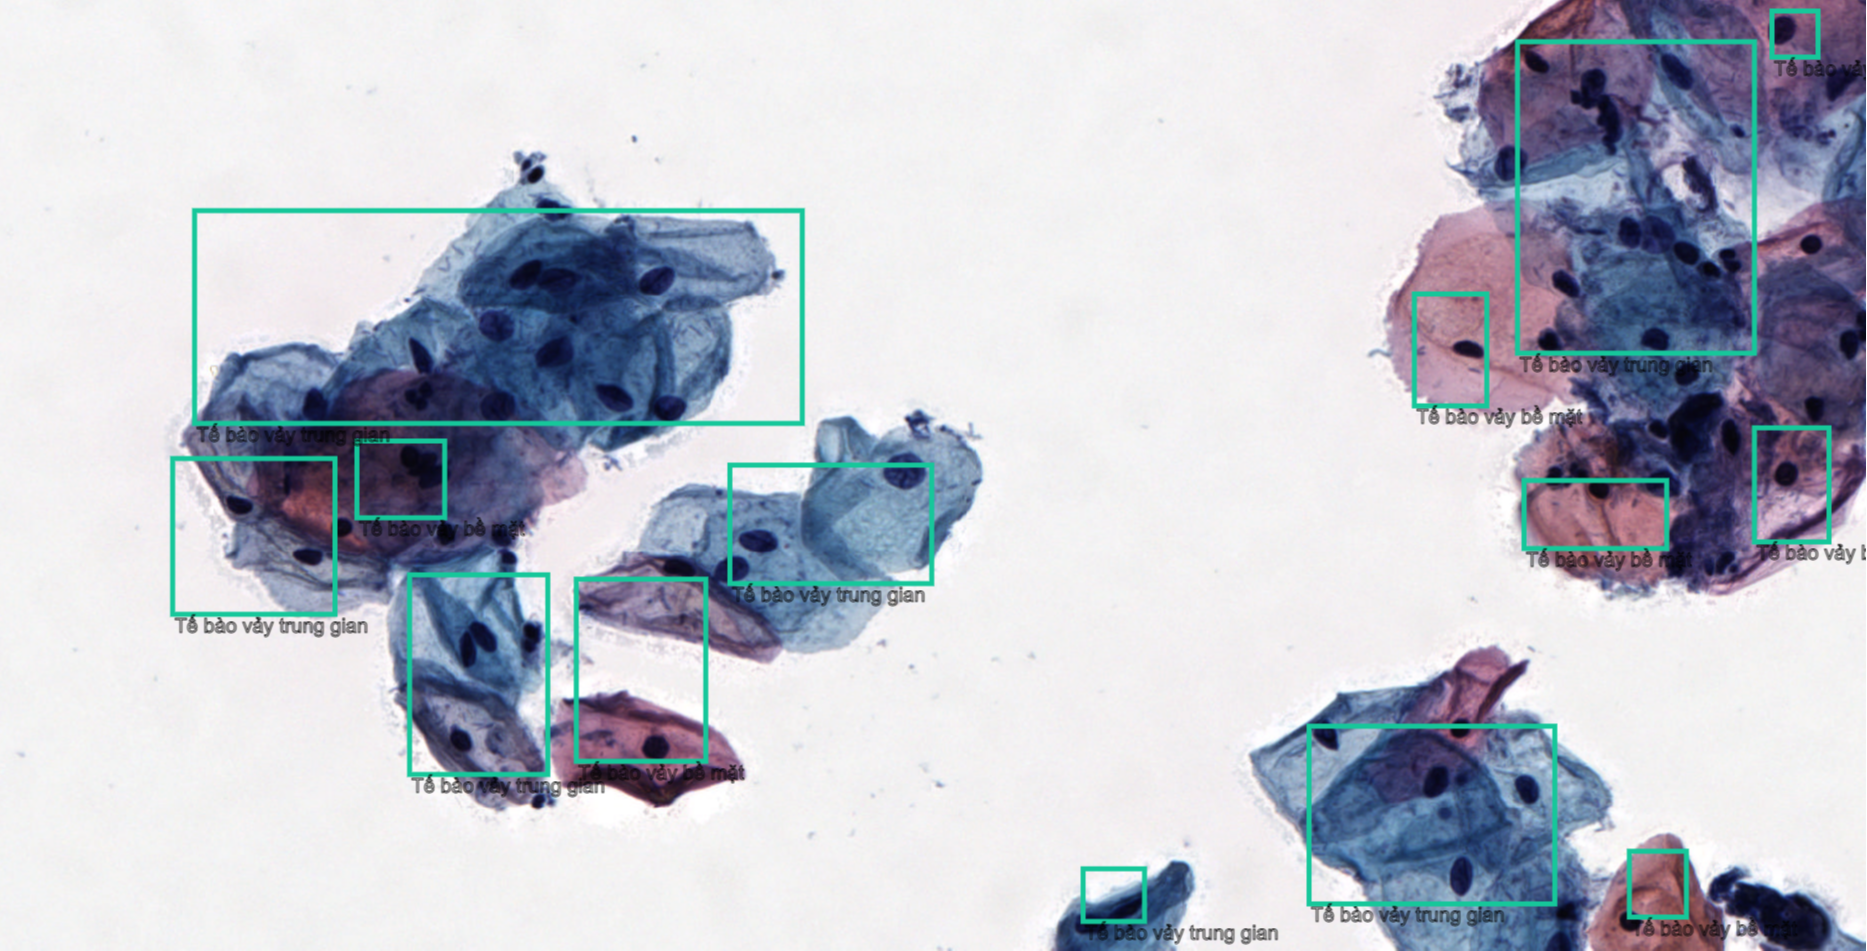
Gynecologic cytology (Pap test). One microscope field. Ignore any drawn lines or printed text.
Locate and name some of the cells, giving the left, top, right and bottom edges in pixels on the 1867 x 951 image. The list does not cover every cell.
Intermediate squamous cell(s) at left=110, top=332, right=393, bottom=529
Intermediate squamous cell(s) at left=537, top=176, right=803, bottom=336
Superficial squamous cell(s) at left=544, top=687, right=750, bottom=825
Intermediate squamous cell(s) at left=785, top=380, right=1007, bottom=588
Intermediate squamous cell(s) at left=1296, top=720, right=1522, bottom=891
Superficial squamous cell(s) at left=1380, top=187, right=1619, bottom=439